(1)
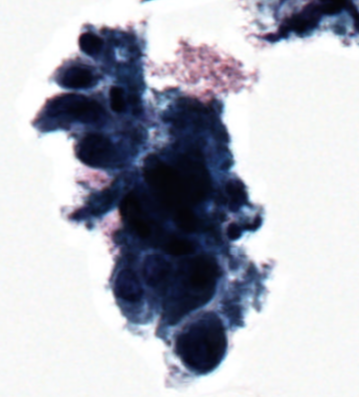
Gynecologic cytology (Pap test).
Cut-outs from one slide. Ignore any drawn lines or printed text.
Finding: endocervical cell(s)
Category: normal cellular component
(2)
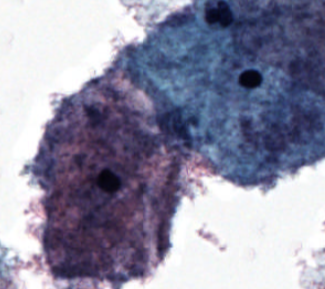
Finding: shift in flora suggestive of bacterial vaginosis
Category: organism
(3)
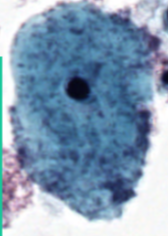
Finding: superficial squamous cell(s)
Category: normal cellular component
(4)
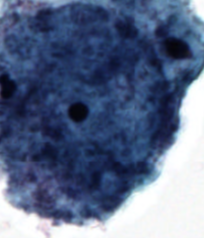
Finding: shift in flora suggestive of bacterial vaginosis
Category: organism